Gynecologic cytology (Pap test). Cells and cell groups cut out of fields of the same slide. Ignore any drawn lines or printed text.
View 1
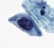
Seen here: high-grade squamous intraepithelial lesion (HSIL) (category: epithelial cell abnormality, squamous).
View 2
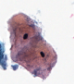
Interpretation: superficial squamous cell(s).
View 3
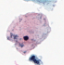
The finding here is superficial squamous cell(s).
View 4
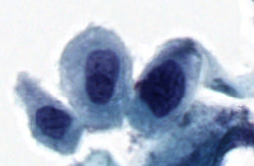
Read as high-grade squamous intraepithelial lesion (HSIL).
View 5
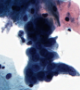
This shows high-grade squamous intraepithelial lesion (HSIL).